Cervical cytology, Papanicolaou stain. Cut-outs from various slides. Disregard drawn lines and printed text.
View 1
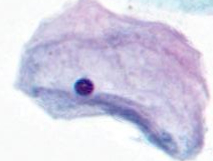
This shows superficial squamous cell(s).
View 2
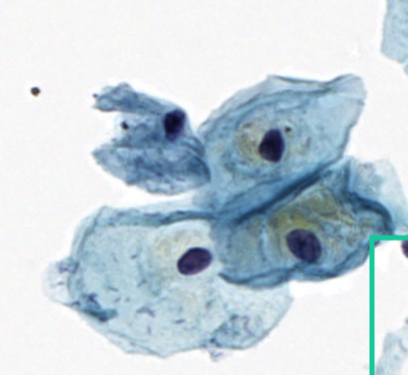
Read as intermediate squamous cell(s).
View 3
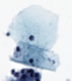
Interpretation: superficial squamous cell(s).
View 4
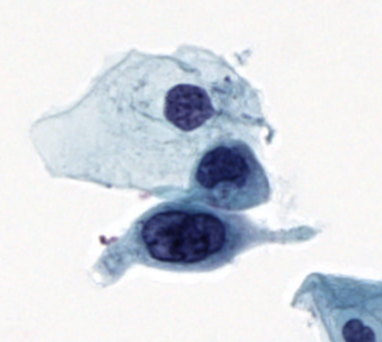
ASC-H.
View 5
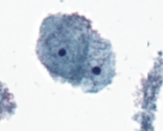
This shows superficial squamous cell(s).
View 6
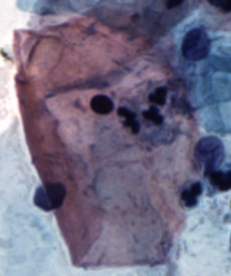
Interpretation: superficial squamous cell(s).
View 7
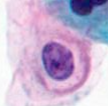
This shows low-grade squamous intraepithelial lesion (LSIL).
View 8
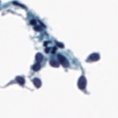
This shows endocervical glandular cell(s).